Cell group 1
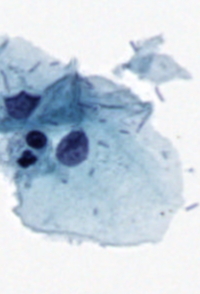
Cervical Pap test under the microscope.
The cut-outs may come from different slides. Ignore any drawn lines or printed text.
{"finding": "intermediate squamous cell(s)", "category": "normal cellular component"}
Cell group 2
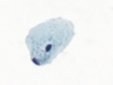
{"finding": "superficial squamous cell(s)", "category": "normal cellular component"}
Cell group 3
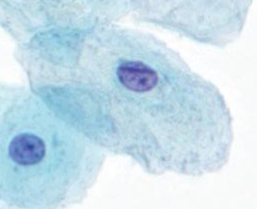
{"finding": "intermediate squamous cell(s)", "category": "normal cellular component"}
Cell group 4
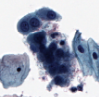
{"finding": "endocervical cell(s)", "category": "normal cellular component"}